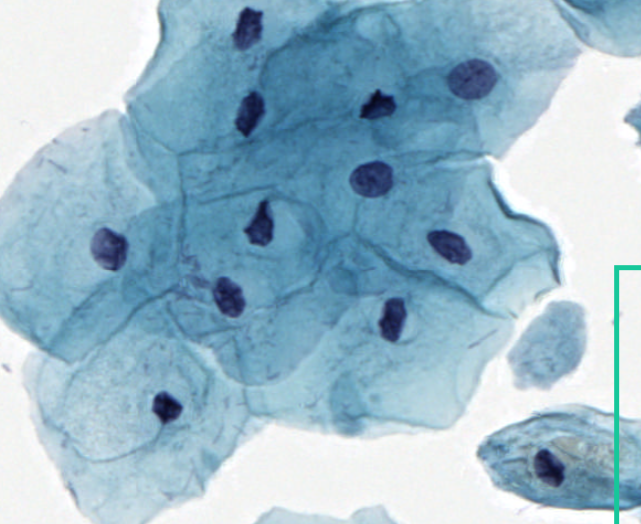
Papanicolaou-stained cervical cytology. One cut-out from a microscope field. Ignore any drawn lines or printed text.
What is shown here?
Intermediate squamous cell(s).